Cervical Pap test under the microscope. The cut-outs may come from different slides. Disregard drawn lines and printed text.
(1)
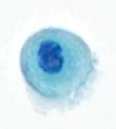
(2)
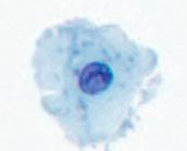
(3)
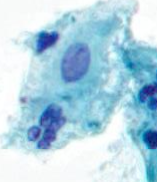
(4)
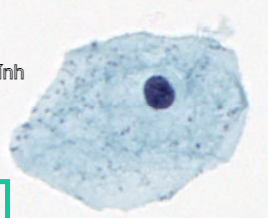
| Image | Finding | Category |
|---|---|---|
| 1 | parabasal cell(s) | normal cellular component |
| 2 | intermediate squamous cell(s) | normal cellular component |
| 3 | squamous metaplasia | non-neoplastic finding |
| 4 | intermediate squamous cell(s) | normal cellular component |